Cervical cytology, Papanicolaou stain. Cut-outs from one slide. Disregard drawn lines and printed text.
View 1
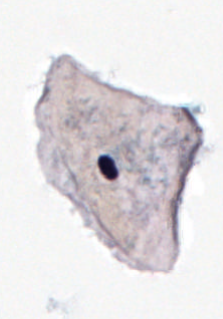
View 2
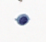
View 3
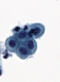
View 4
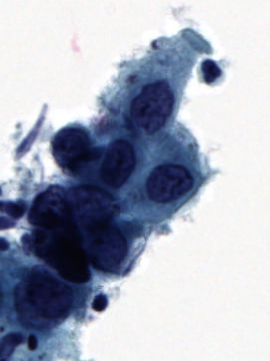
{"view_1": "superficial squamous cell(s)", "view_2": "basal cell(s)", "view_3": "parabasal cell(s)", "view_4": "HSIL"}